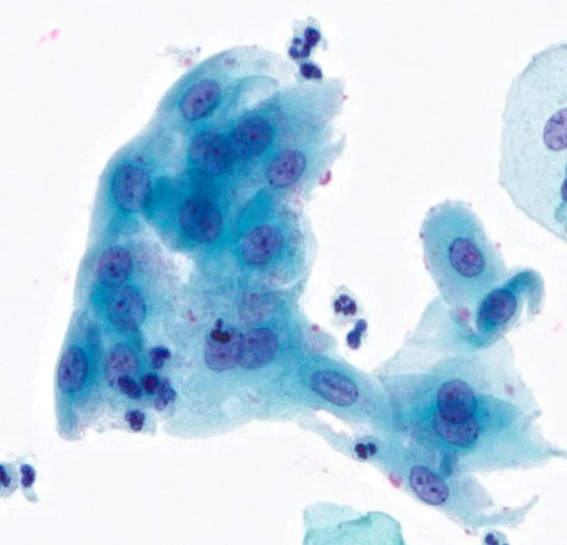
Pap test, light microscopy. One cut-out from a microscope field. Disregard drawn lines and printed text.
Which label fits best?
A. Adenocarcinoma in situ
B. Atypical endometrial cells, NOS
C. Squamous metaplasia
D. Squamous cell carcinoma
C. Squamous metaplasia